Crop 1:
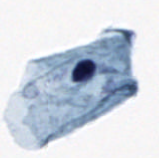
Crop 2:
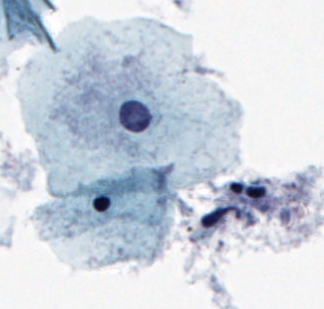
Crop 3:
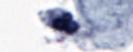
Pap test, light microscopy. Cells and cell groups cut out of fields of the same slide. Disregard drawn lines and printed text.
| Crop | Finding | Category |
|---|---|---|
| 1 | intermediate squamous cell(s) | normal cellular component |
| 2 | intermediate squamous cell(s) | normal cellular component |
| 3 | polymorphonuclear neutrophil(s) | - |